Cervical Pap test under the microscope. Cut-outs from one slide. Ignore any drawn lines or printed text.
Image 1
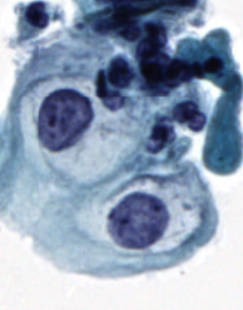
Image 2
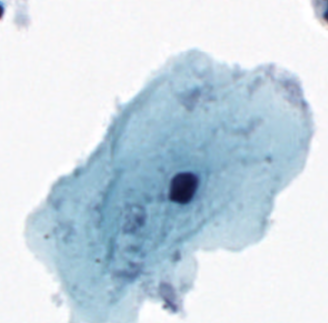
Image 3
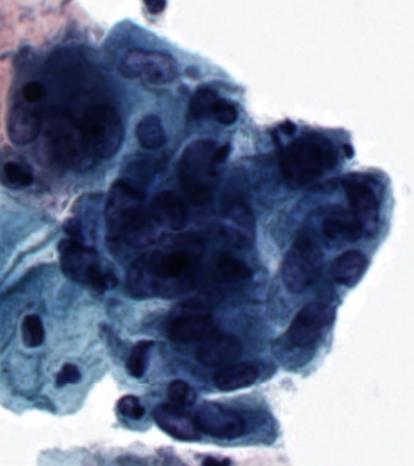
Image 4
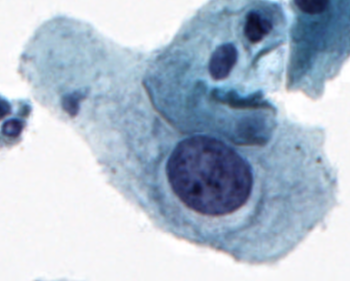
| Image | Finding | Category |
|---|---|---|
| 1 | low-grade squamous intraepithelial lesion (LSIL) | epithelial cell abnormality, squamous |
| 2 | intermediate squamous cell(s) | normal cellular component |
| 3 | endocervical glandular cell(s) | normal cellular component |
| 4 | low-grade squamous intraepithelial lesion (LSIL) | epithelial cell abnormality, squamous |